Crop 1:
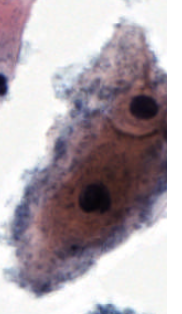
Cervical Pap test under the microscope.
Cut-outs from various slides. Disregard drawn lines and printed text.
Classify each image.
Seen here: Gardnerella vaginalis (category: organism).
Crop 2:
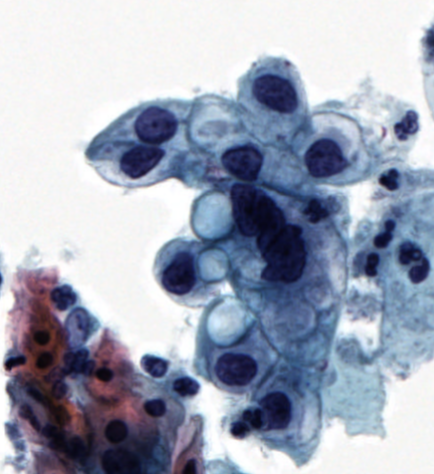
ASC-H.
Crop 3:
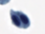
ASC-H. Category: epithelial cell abnormality, squamous.
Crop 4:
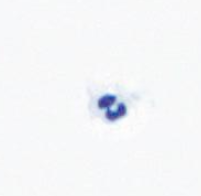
Neutrophil(s).